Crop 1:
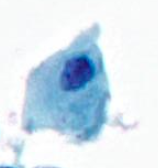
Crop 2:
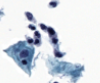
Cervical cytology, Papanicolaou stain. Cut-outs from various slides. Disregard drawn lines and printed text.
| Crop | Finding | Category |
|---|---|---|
| 1 | squamous metaplasia | non-neoplastic finding |
| 2 | neutrophil(s) | - |